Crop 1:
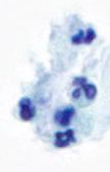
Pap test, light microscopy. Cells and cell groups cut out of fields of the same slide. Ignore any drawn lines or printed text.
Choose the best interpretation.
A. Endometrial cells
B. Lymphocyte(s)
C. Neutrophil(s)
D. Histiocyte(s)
C. Neutrophil(s)
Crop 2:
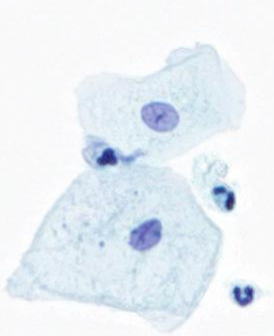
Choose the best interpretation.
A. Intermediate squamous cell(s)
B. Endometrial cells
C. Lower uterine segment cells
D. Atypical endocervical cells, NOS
A. Intermediate squamous cell(s)
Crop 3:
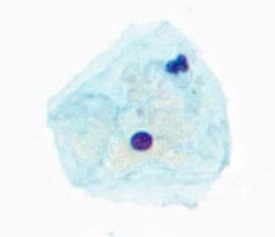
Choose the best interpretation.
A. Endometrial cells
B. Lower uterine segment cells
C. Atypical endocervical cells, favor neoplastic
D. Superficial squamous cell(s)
D. Superficial squamous cell(s)